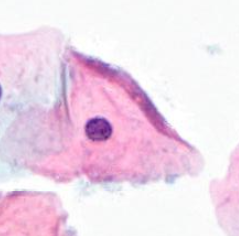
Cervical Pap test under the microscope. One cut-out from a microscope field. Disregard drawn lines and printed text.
Superficial squamous cell(s). Category: normal cellular component.